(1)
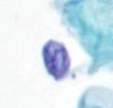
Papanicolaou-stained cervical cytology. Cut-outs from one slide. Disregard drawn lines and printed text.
Interpretation: lymphocyte(s).
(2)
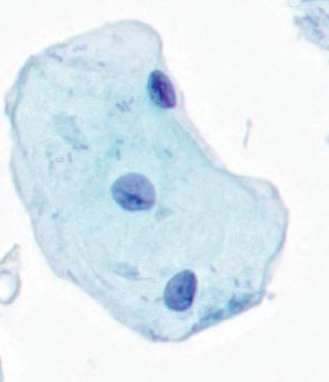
The finding here is intermediate squamous cell(s).
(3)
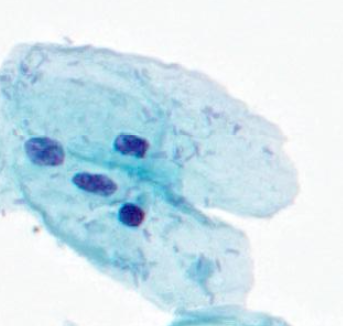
This shows intermediate squamous cell(s).
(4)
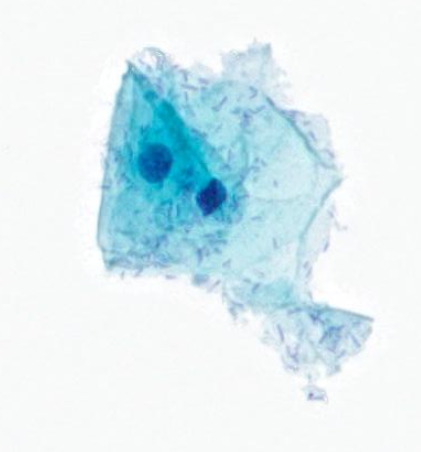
Seen here: intermediate squamous cell(s) (category: normal cellular component).